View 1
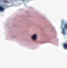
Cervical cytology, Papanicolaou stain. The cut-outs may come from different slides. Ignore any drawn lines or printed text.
{"finding": "superficial squamous cell(s)", "category": "normal cellular component"}
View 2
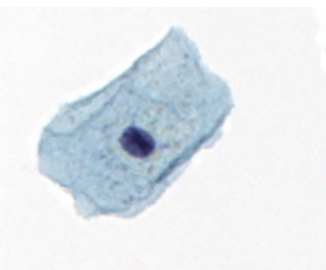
{"finding": "intermediate squamous cell(s)", "category": "normal cellular component"}
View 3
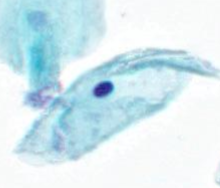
{"finding": "intermediate squamous cell(s)", "category": "normal cellular component"}
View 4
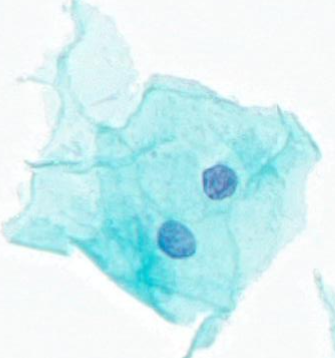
{"finding": "intermediate squamous cell(s)", "category": "normal cellular component"}
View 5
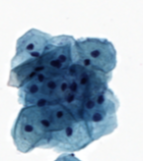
{"finding": "intermediate squamous cell(s)", "category": "normal cellular component"}
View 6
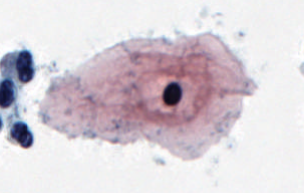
{"finding": "superficial squamous cell(s)", "category": "normal cellular component"}
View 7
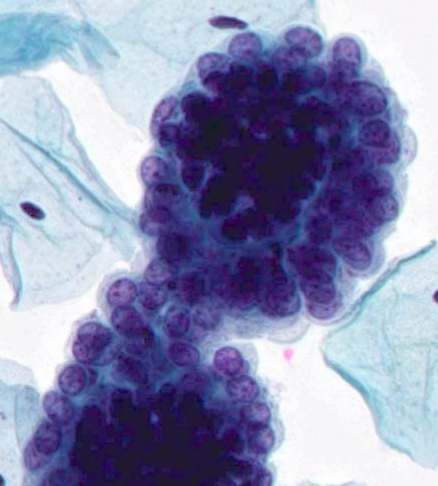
{"finding": "endometrial cells"}
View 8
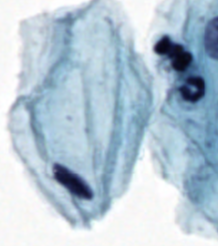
{"finding": "superficial squamous cell(s)", "category": "normal cellular component"}